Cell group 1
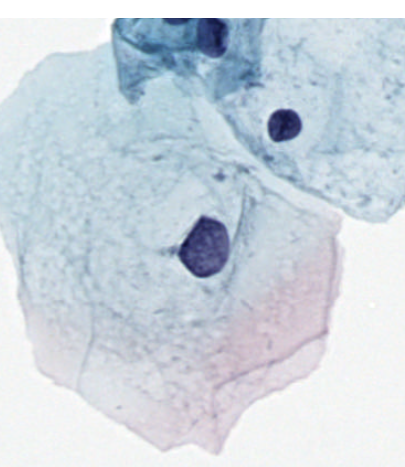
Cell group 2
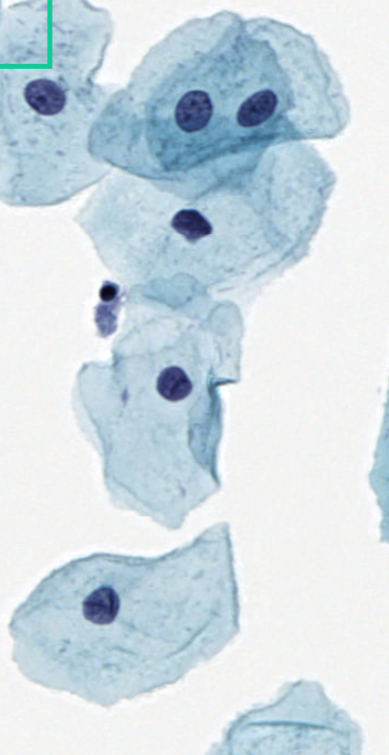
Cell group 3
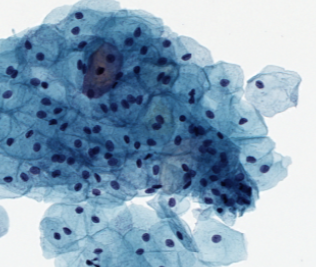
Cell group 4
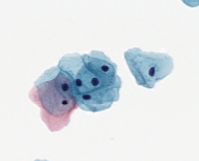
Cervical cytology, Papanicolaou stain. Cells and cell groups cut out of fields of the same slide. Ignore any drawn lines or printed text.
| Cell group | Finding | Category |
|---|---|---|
| 1 | intermediate squamous cell(s) | normal cellular component |
| 2 | intermediate squamous cell(s) | normal cellular component |
| 3 | intermediate squamous cell(s) | normal cellular component |
| 4 | intermediate squamous cell(s) | normal cellular component |